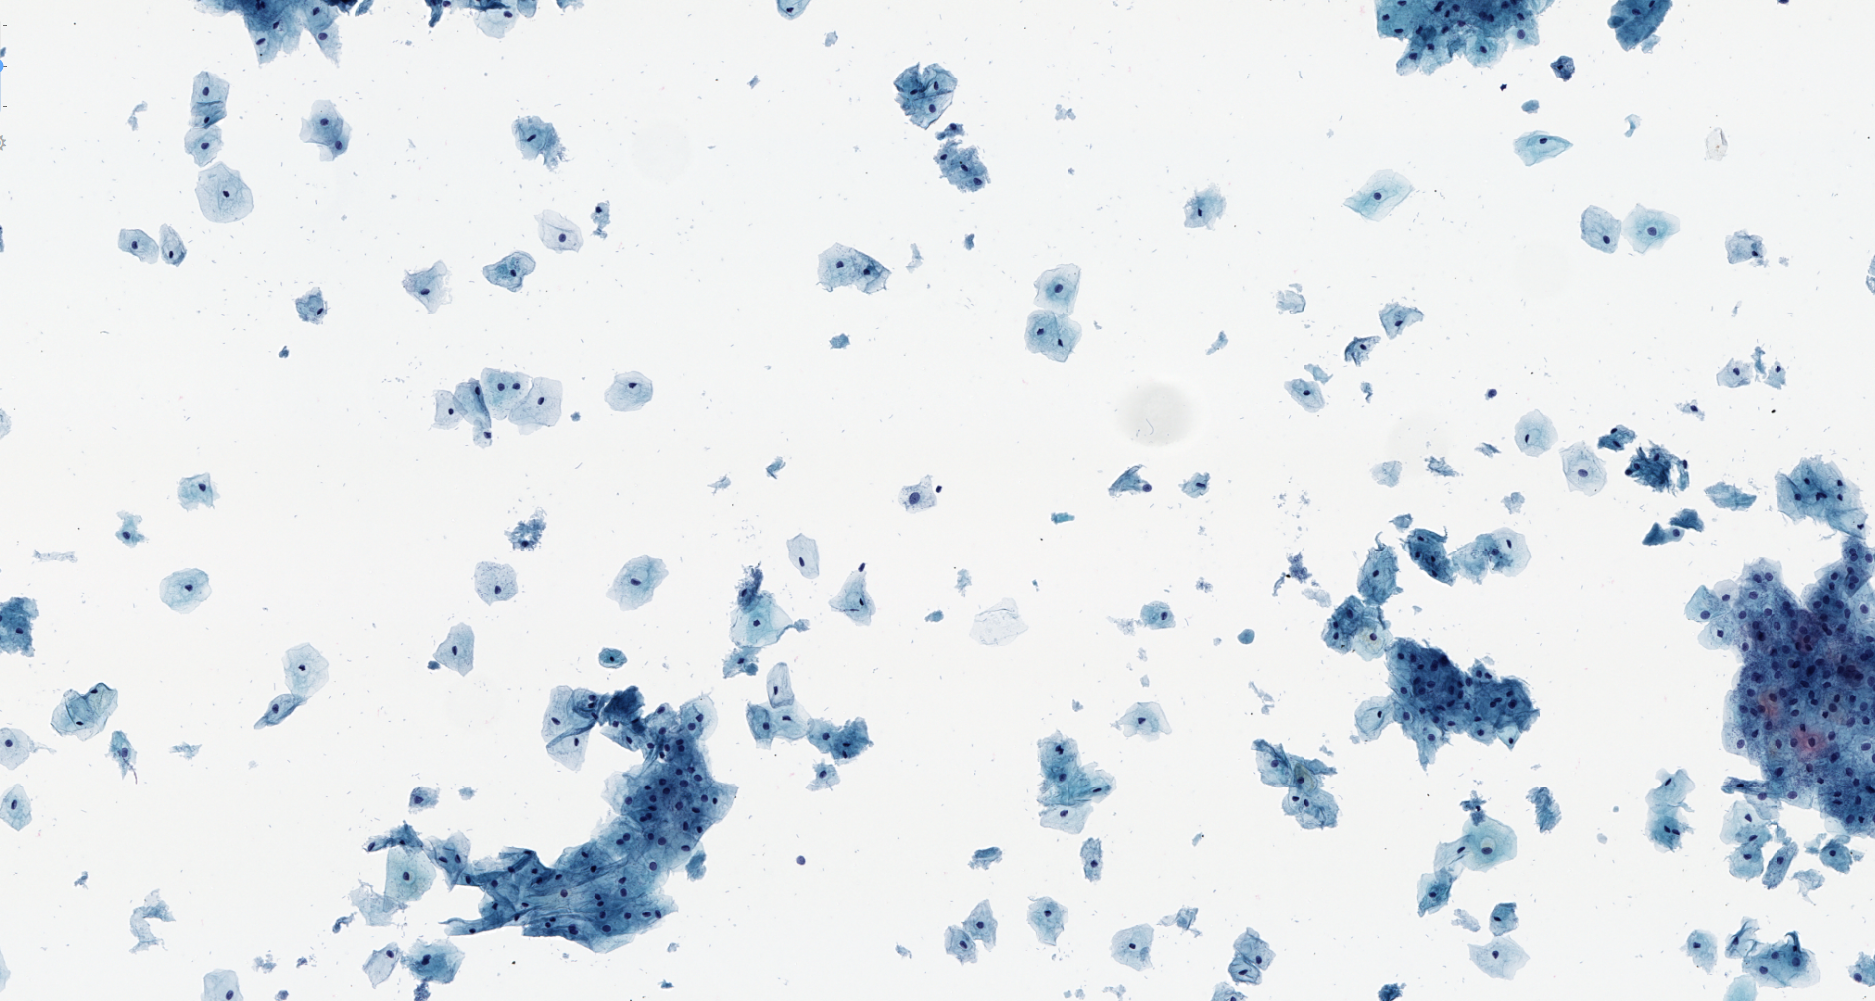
Papanicolaou-stained cervical cytology.
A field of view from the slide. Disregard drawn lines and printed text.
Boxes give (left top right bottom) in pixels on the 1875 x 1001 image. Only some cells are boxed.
Fungal organisms morphologically consistent with Candida spp. at (95 723 157 791)
Superficial squamous cell(s) at (408 338 681 452)
Superficial squamous cell(s) at (1016 249 1108 371)